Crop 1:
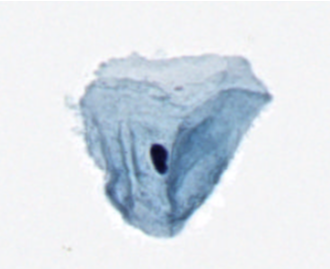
Pap test, light microscopy.
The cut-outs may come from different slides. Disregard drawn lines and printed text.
Read as superficial squamous cell(s).
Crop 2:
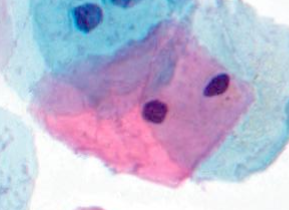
Superficial squamous cell(s). Category: normal cellular component.
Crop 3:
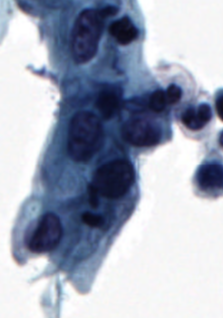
Seen here: squamous metaplasia (category: non-neoplastic finding).
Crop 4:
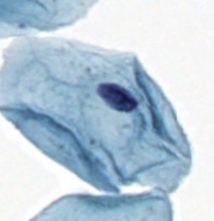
Intermediate squamous cell(s). Category: normal cellular component.
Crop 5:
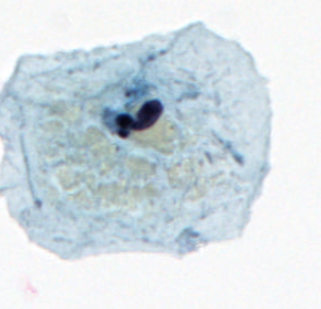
This shows superficial squamous cell(s).
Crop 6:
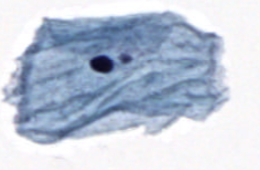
Seen here: superficial squamous cell(s) (category: normal cellular component).